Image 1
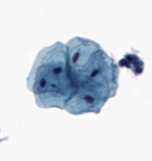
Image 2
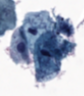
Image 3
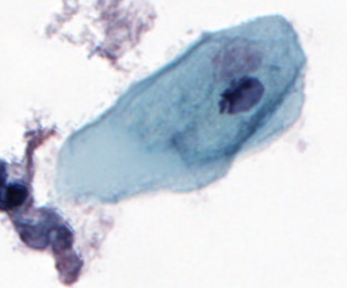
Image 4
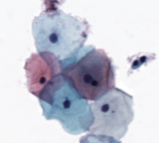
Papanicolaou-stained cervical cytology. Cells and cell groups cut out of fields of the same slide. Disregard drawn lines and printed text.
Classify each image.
Image 1: intermediate squamous cell(s)
Image 2: intermediate squamous cell(s)
Image 3: intermediate squamous cell(s)
Image 4: intermediate squamous cell(s)